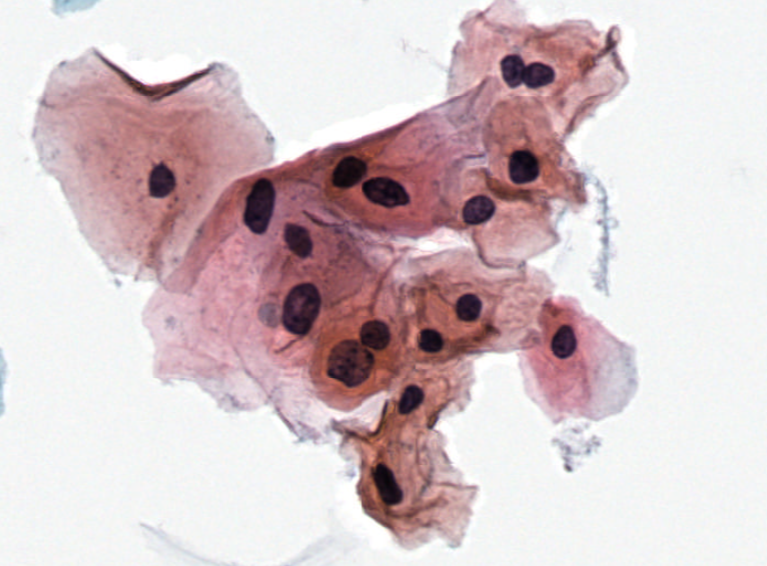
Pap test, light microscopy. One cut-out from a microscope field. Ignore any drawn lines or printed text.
This shows LSIL.